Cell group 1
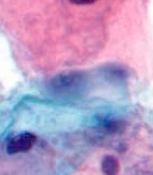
Papanicolaou-stained cervical cytology.
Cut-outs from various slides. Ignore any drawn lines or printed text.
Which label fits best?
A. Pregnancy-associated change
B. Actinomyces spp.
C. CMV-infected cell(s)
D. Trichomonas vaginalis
D. Trichomonas vaginalis
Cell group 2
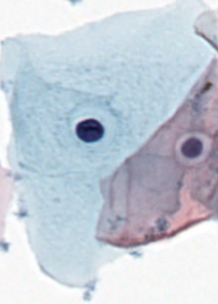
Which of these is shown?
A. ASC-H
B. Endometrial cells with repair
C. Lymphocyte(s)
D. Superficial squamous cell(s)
D. Superficial squamous cell(s)
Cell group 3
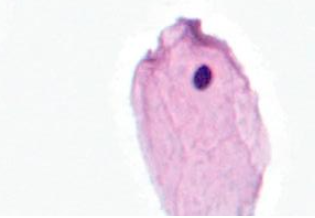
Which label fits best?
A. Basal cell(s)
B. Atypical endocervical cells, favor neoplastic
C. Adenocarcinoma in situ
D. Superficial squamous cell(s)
D. Superficial squamous cell(s)